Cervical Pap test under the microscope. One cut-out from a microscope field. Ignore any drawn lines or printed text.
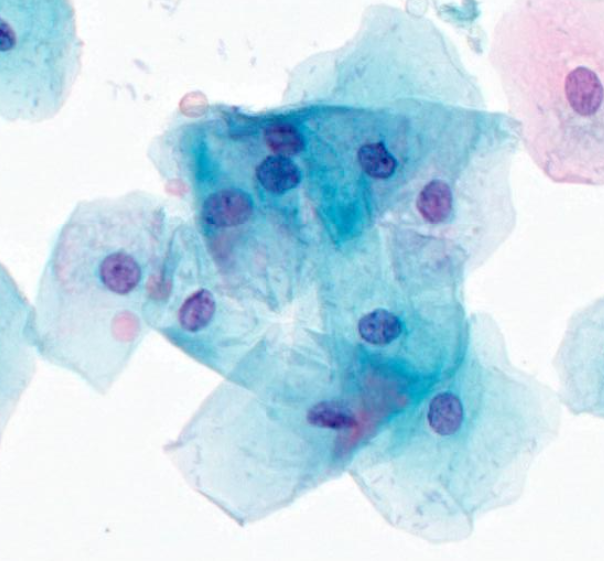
Intermediate squamous cell(s). Category: normal cellular component.